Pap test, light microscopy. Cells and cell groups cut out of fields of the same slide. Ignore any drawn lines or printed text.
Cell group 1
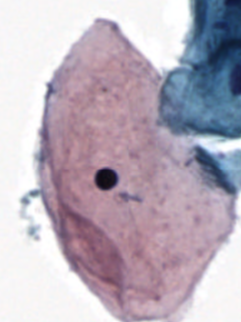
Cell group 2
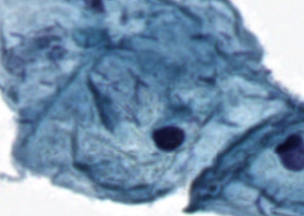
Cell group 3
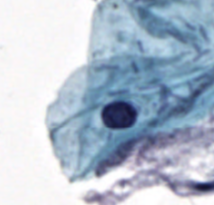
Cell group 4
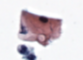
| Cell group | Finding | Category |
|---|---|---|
| 1 | superficial squamous cell(s) | normal cellular component |
| 2 | superficial squamous cell(s) | normal cellular component |
| 3 | superficial squamous cell(s) | normal cellular component |
| 4 | keratotic change | non-neoplastic finding |